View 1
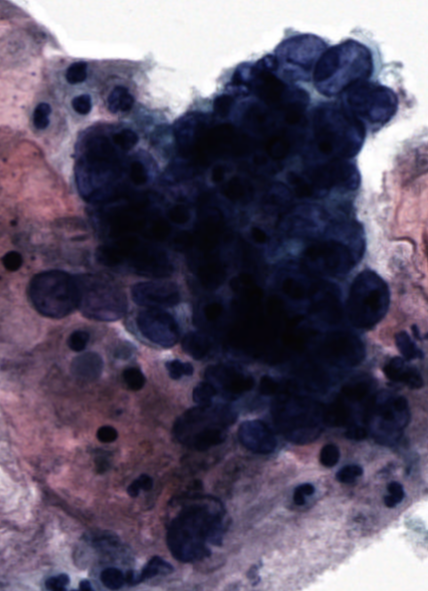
Gynecologic cytology (Pap test).
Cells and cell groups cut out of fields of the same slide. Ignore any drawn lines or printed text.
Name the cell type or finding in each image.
This shows endometrial cells.
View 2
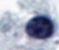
The finding here is lymphocyte(s).
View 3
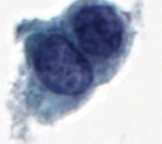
The finding here is HSIL.
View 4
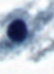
Interpretation: lymphocyte(s).
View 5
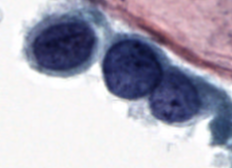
Interpretation: HSIL.
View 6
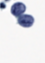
This shows endometrial cells.